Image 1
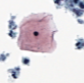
Pap test, light microscopy.
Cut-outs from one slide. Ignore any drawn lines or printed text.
Seen here: superficial squamous cell(s) (category: normal cellular component).
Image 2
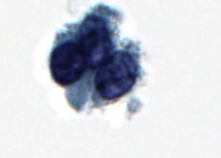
Interpretation: high-grade squamous intraepithelial lesion (HSIL).